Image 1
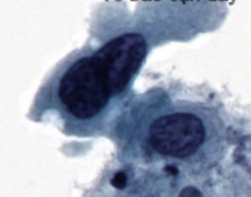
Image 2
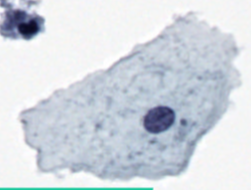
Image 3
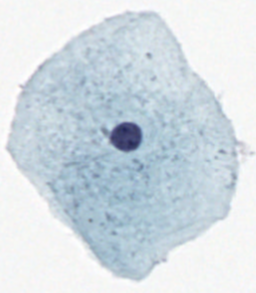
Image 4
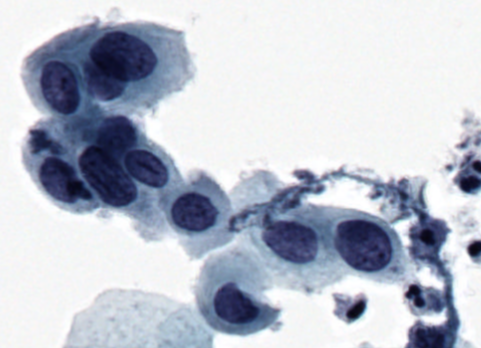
Papanicolaou-stained cervical cytology.
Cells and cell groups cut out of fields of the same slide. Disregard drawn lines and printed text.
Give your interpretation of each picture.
Image 1: HSIL
Image 2: intermediate squamous cell(s)
Image 3: superficial squamous cell(s)
Image 4: HSIL